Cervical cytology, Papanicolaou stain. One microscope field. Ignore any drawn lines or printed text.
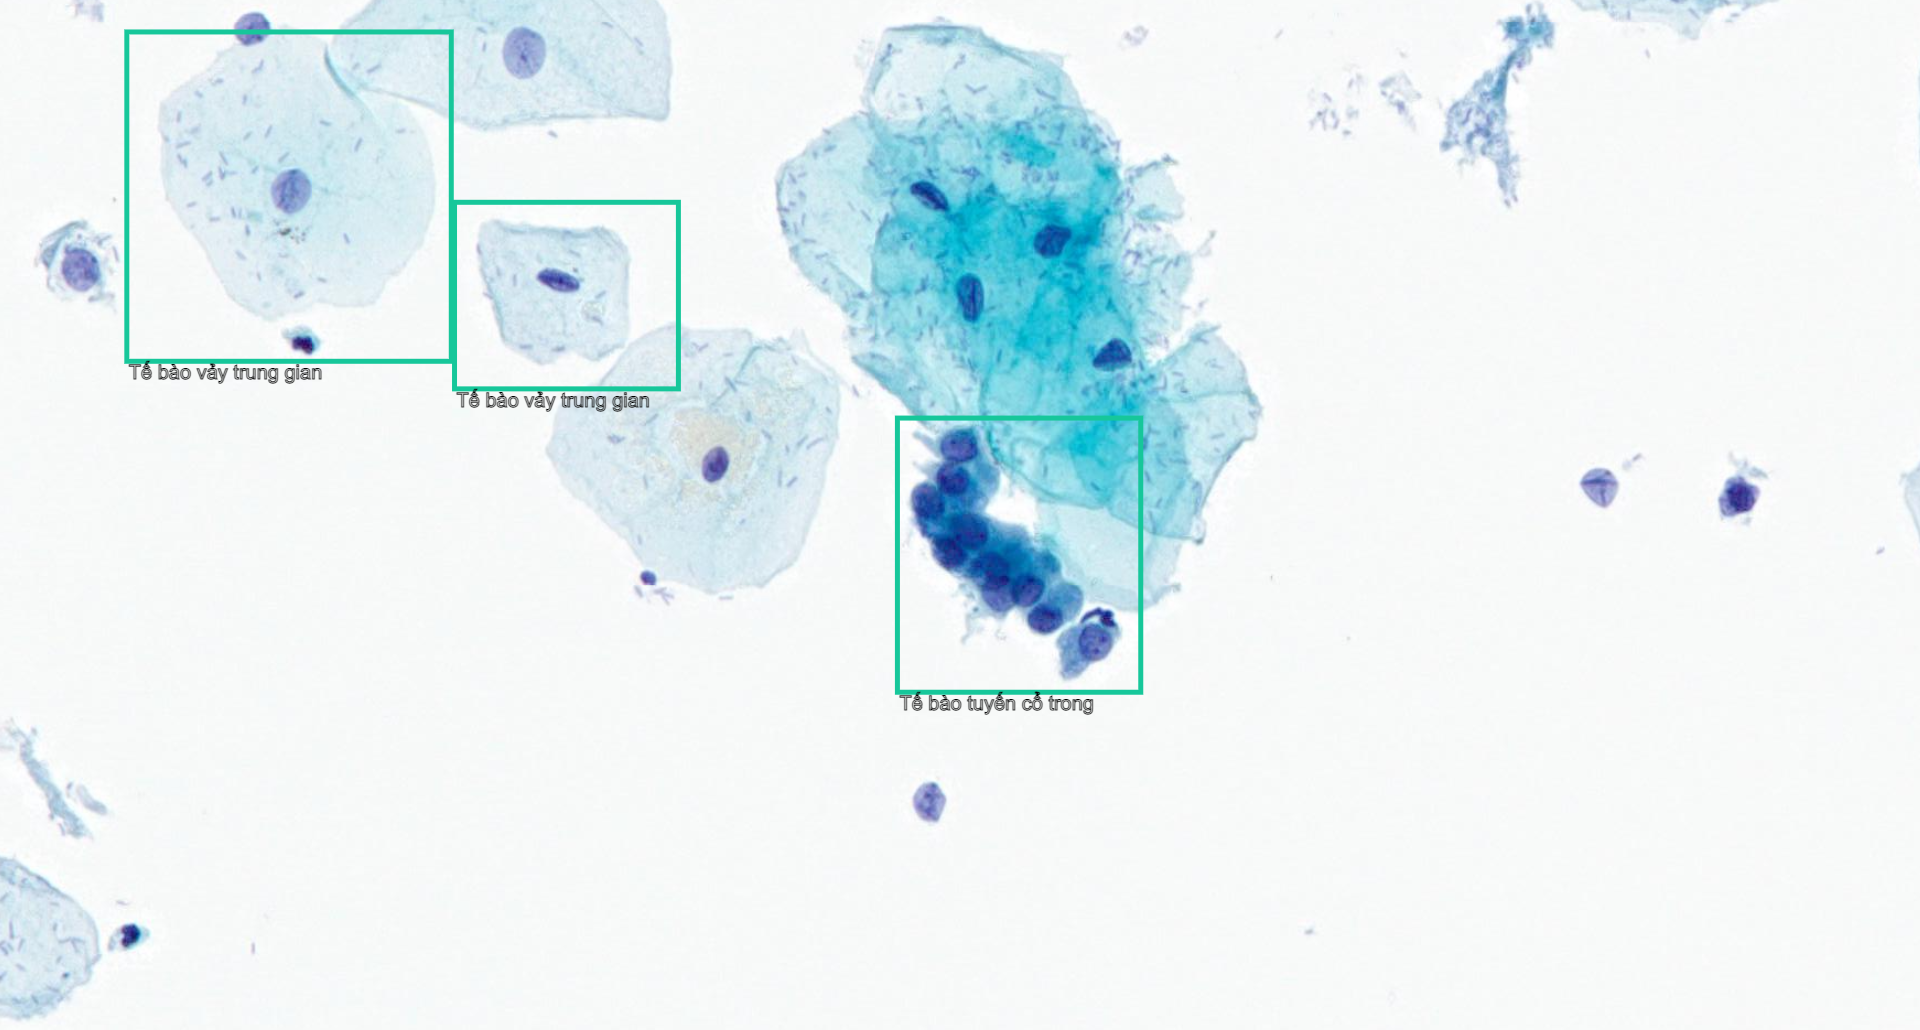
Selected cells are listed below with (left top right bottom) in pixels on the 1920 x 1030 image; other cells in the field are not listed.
- (127 32 451 361): intermediate squamous cell(s)
- (455 202 678 389): intermediate squamous cell(s)
- (516 313 862 616): superficial squamous cell(s)
- (878 748 988 849): lymphocyte(s)
- (897 418 1141 692): endocervical cell(s)
- (1561 439 1640 527): lymphocyte(s)